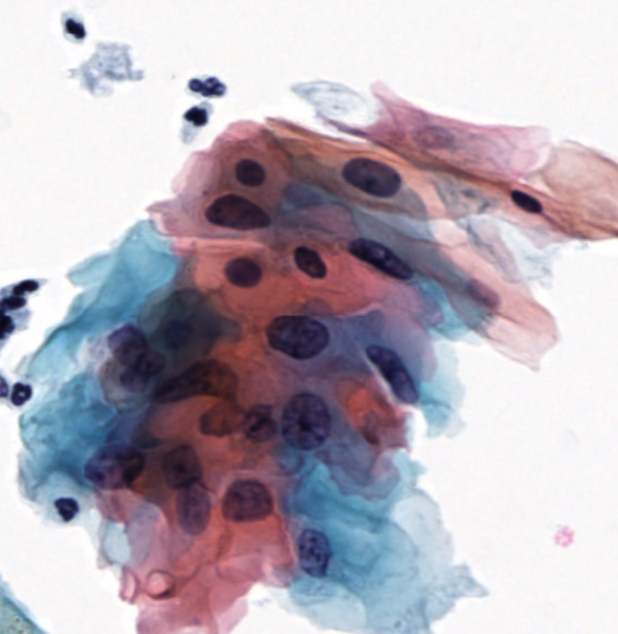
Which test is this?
Cervical cytology, Papanicolaou stain.
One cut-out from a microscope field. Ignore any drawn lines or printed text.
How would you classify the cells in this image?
Seen here: LSIL (category: epithelial cell abnormality, squamous).